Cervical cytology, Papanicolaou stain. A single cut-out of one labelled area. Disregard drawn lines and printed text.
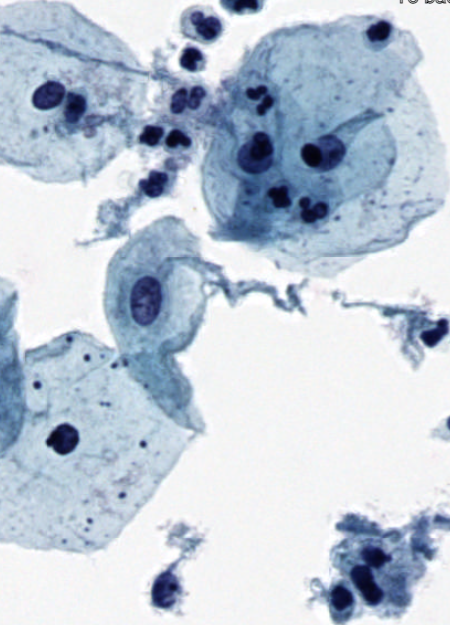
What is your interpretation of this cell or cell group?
Interpretation: intermediate squamous cell(s).